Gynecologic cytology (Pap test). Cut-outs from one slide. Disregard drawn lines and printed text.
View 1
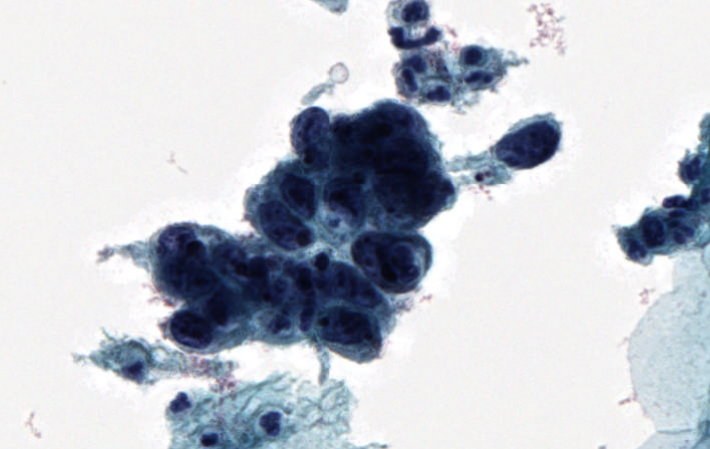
The finding here is high-grade squamous intraepithelial lesion (HSIL).
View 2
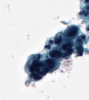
Seen here: high-grade squamous intraepithelial lesion (HSIL) (category: epithelial cell abnormality, squamous).
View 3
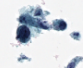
The finding here is high-grade squamous intraepithelial lesion (HSIL).
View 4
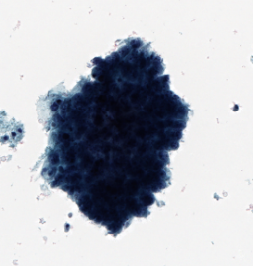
This shows high-grade squamous intraepithelial lesion (HSIL).
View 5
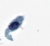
LSIL.